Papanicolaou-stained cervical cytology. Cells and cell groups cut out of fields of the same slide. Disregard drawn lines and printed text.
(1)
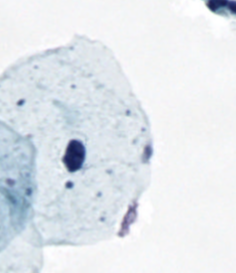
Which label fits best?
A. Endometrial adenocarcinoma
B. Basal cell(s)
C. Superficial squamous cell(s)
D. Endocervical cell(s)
C. Superficial squamous cell(s)
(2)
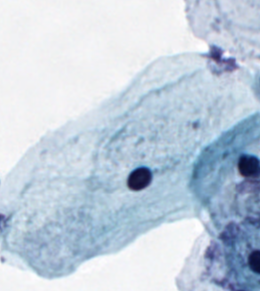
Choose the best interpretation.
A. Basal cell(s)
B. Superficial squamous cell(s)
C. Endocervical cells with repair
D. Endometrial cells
B. Superficial squamous cell(s)